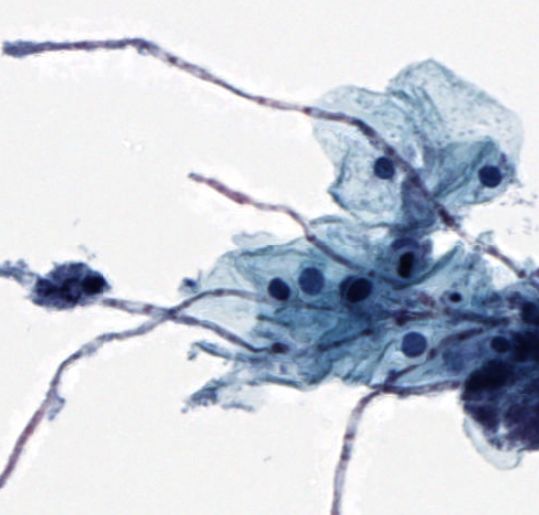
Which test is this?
Gynecologic cytology (Pap test).
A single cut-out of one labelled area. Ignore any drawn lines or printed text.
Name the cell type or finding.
Candida spp. Category: organism.